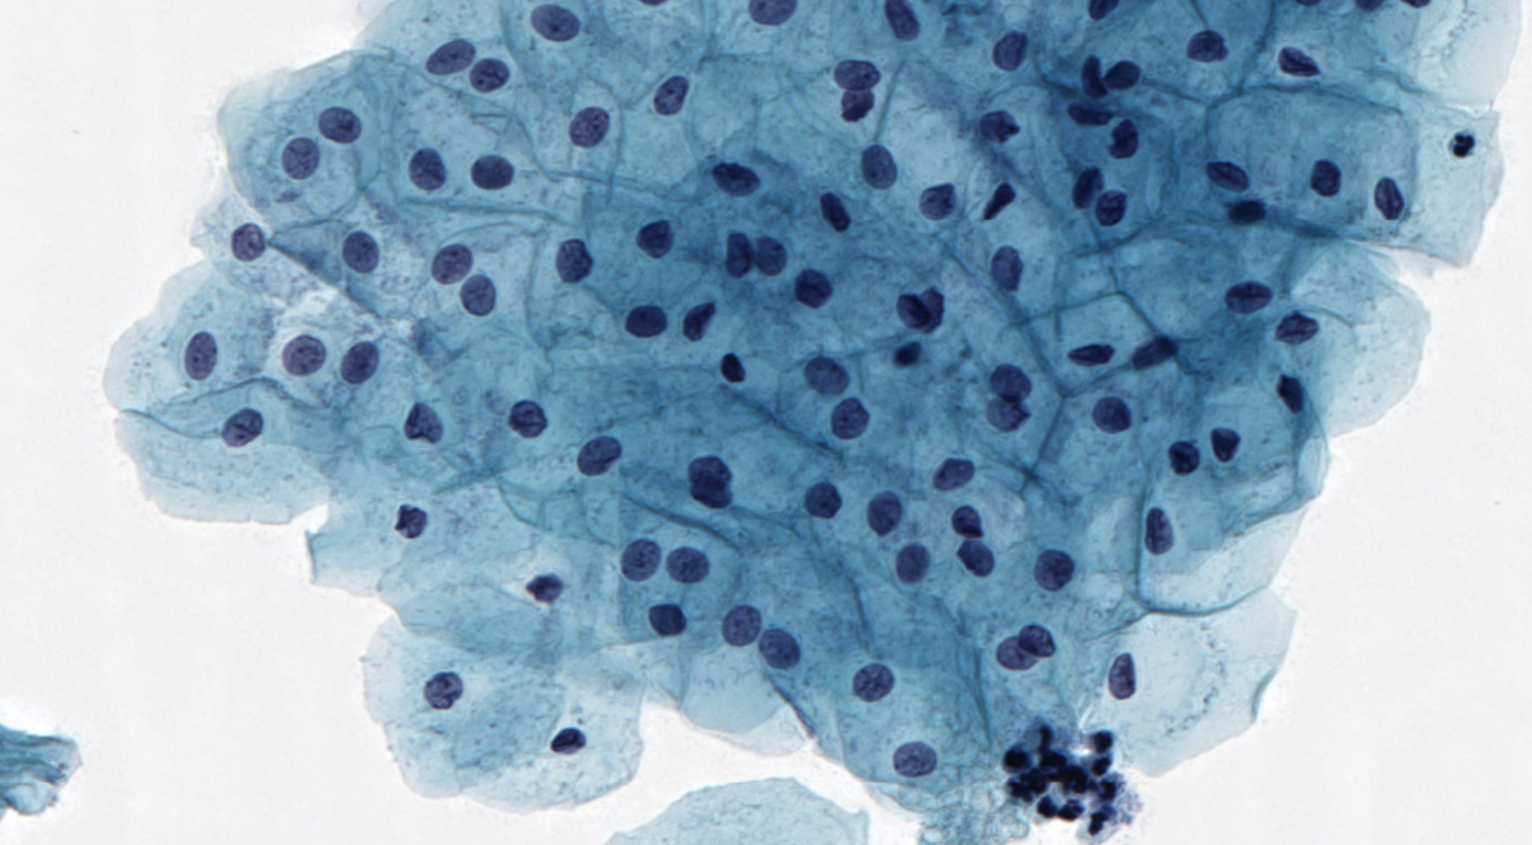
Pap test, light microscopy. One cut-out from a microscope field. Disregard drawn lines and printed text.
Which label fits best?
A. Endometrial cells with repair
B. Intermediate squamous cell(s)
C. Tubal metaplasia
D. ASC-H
B. Intermediate squamous cell(s)